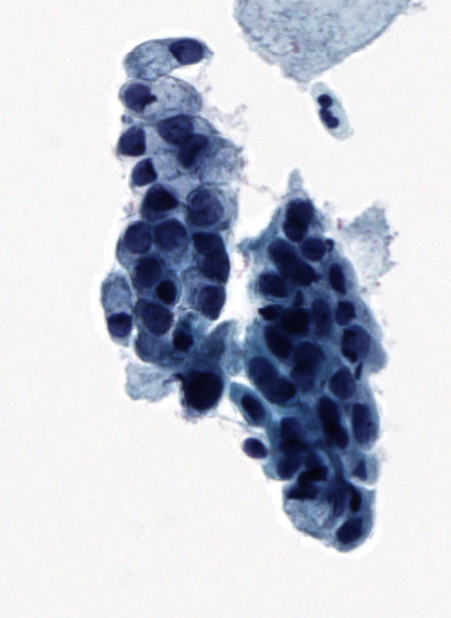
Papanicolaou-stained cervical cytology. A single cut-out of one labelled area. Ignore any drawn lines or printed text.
Endocervical cell(s).